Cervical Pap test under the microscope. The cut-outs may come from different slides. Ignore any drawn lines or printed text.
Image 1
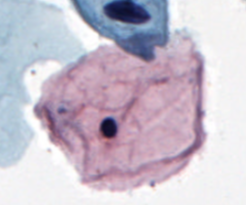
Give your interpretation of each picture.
Superficial squamous cell(s).
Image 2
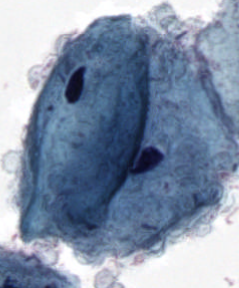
Seen here: intermediate squamous cell(s) (category: normal cellular component).
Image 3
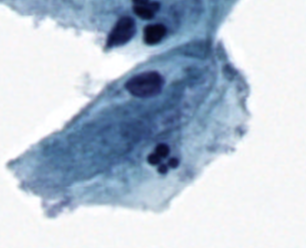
Read as intermediate squamous cell(s).
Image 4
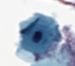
Intermediate squamous cell(s). Category: normal cellular component.
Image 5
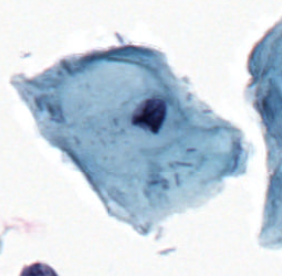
The finding here is intermediate squamous cell(s).